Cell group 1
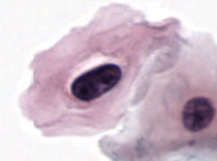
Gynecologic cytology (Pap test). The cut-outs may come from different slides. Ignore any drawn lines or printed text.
Finding: ASC-US
Category: epithelial cell abnormality, squamous
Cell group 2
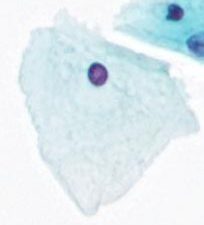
Finding: superficial squamous cell(s)
Category: normal cellular component
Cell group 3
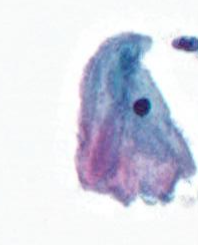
Finding: superficial squamous cell(s)
Category: normal cellular component